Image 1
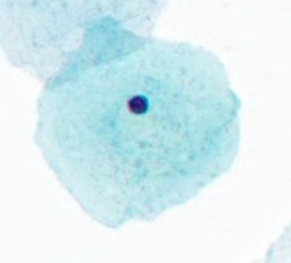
Pap test, light microscopy.
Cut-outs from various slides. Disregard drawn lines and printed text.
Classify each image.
Seen here: superficial squamous cell(s) (category: normal cellular component).
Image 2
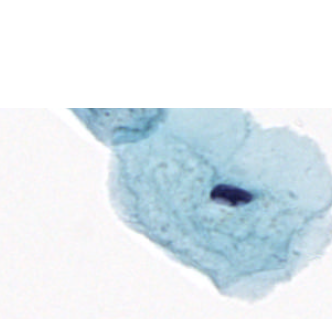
This shows intermediate squamous cell(s).
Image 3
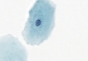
This shows superficial squamous cell(s).
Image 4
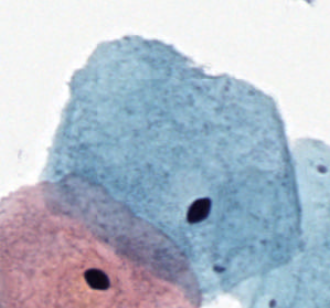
Seen here: superficial squamous cell(s) (category: normal cellular component).